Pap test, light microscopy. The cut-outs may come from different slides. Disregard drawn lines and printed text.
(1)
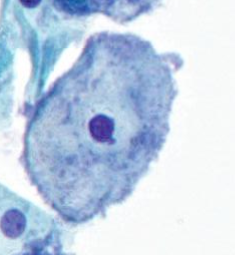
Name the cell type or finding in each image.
This shows Gardnerella vaginalis.
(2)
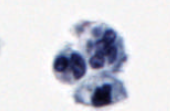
The finding here is polymorphonuclear neutrophil(s).
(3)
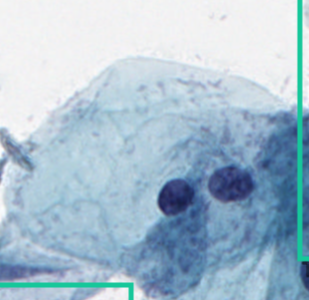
The finding here is intermediate squamous cell(s).
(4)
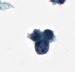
This shows high-grade squamous intraepithelial lesion (HSIL).
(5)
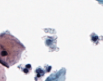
Seen here: Trichomonas vaginalis (category: organism).